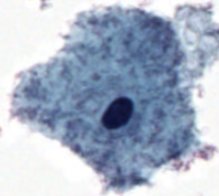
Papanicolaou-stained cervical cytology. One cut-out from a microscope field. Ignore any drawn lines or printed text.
Read as Gardnerella vaginalis (shift in flora suggestive of bacterial vaginosis).